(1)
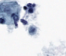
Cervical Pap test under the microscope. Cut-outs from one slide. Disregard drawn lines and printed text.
Trichomonas vaginalis.
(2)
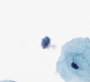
Trichomonas vaginalis. Category: organism.
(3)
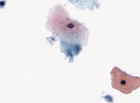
The finding here is Trichomonas vaginalis.
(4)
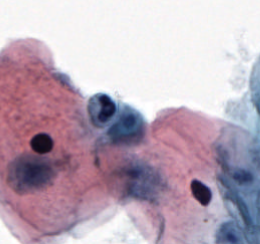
Trichomonas vaginalis. Category: organism.
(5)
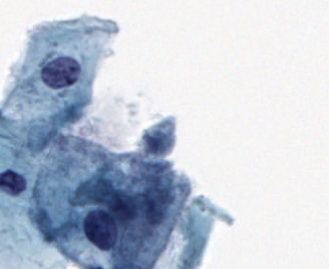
The finding here is Trichomonas vaginalis.
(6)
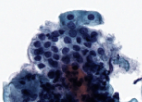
Endocervical cell(s). Category: normal cellular component.